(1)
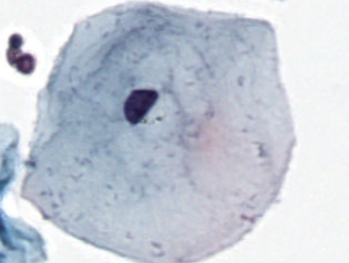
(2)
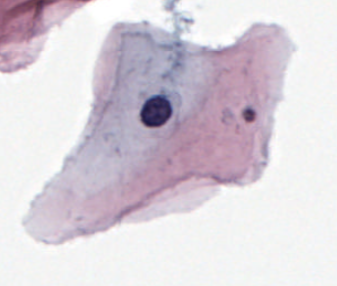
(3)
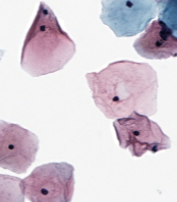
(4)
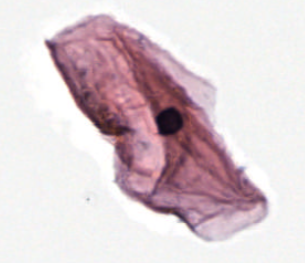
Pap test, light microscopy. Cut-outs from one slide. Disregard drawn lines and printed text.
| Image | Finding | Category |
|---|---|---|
| 1 | superficial squamous cell(s) | normal cellular component |
| 2 | superficial squamous cell(s) | normal cellular component |
| 3 | superficial squamous cell(s) | normal cellular component |
| 4 | superficial squamous cell(s) | normal cellular component |